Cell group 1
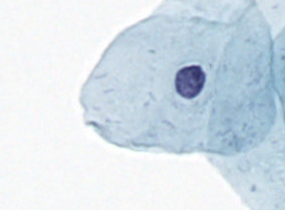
Cervical cytology, Papanicolaou stain.
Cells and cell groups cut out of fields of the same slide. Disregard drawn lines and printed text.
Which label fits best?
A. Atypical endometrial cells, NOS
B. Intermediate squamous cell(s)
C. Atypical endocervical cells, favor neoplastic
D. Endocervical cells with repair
B. Intermediate squamous cell(s)
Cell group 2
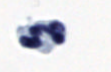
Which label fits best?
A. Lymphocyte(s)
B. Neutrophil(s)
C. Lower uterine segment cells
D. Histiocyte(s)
B. Neutrophil(s)
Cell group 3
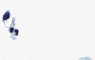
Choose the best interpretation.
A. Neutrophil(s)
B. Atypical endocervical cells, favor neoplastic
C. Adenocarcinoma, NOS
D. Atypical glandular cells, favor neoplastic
A. Neutrophil(s)